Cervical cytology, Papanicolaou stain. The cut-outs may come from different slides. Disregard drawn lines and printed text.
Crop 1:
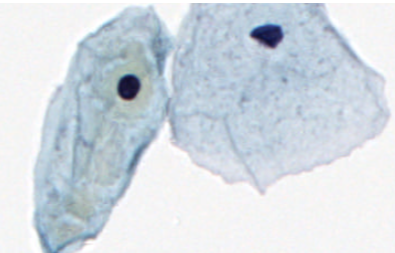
Finding: superficial squamous cell(s)
Category: normal cellular component
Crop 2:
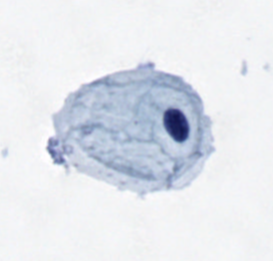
Finding: intermediate squamous cell(s)
Category: normal cellular component
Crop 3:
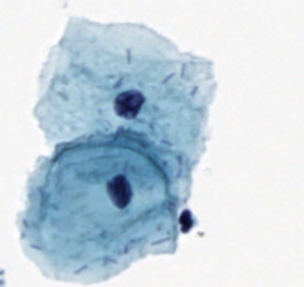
Finding: intermediate squamous cell(s)
Category: normal cellular component
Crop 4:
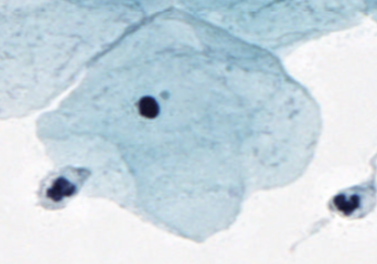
Finding: superficial squamous cell(s)
Category: normal cellular component
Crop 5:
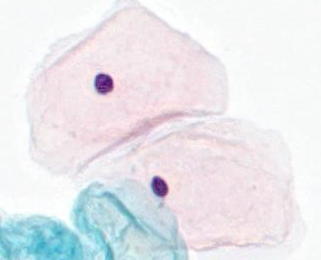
Finding: superficial squamous cell(s)
Category: normal cellular component